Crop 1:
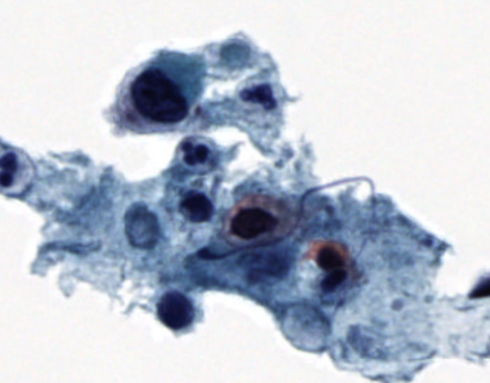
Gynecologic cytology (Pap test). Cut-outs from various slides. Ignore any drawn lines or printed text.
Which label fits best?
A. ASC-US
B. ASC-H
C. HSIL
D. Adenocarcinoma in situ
C. HSIL
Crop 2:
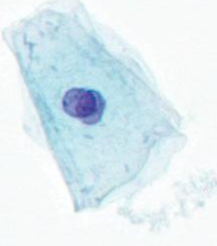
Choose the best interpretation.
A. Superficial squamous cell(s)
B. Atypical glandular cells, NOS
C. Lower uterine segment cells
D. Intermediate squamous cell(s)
D. Intermediate squamous cell(s)
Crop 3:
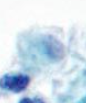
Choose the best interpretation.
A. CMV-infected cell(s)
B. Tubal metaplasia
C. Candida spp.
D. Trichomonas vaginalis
D. Trichomonas vaginalis